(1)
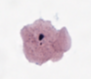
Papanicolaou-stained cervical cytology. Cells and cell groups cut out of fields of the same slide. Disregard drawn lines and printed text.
Superficial squamous cell(s).
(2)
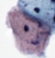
Seen here: superficial squamous cell(s) (category: normal cellular component).
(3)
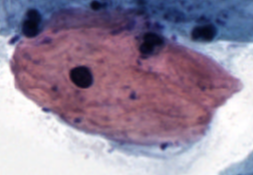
Read as superficial squamous cell(s).
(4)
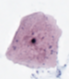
This shows superficial squamous cell(s).